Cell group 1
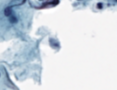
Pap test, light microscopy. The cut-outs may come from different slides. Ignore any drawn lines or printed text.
{"finding": "Trichomonas vaginalis", "category": "organism"}
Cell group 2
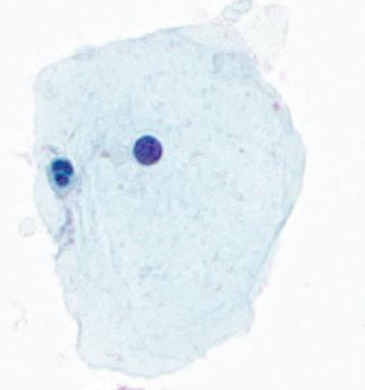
{"finding": "superficial squamous cell(s)", "category": "normal cellular component"}